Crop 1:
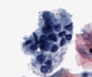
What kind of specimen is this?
Papanicolaou-stained cervical cytology.
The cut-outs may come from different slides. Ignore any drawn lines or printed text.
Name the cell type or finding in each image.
This shows endocervical glandular cell(s).
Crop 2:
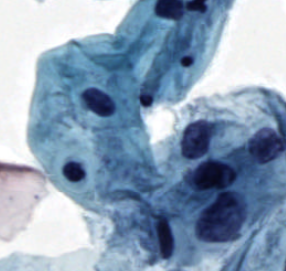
This shows atypical squamous cells of undetermined significance (ASC-US).
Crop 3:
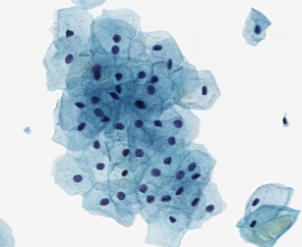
This shows intermediate squamous cell(s).
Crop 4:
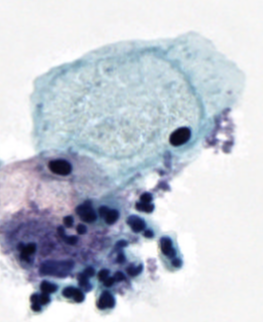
Superficial squamous cell(s). Category: normal cellular component.
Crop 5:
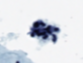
Read as endocervical glandular cell(s).
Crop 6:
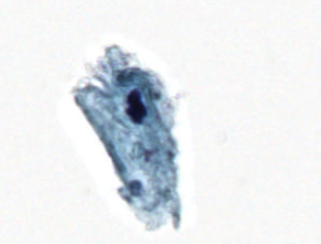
Seen here: intermediate squamous cell(s) (category: normal cellular component).
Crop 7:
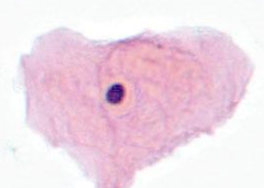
The finding here is superficial squamous cell(s).
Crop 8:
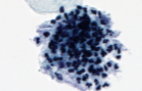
This shows polymorphonuclear neutrophil(s).